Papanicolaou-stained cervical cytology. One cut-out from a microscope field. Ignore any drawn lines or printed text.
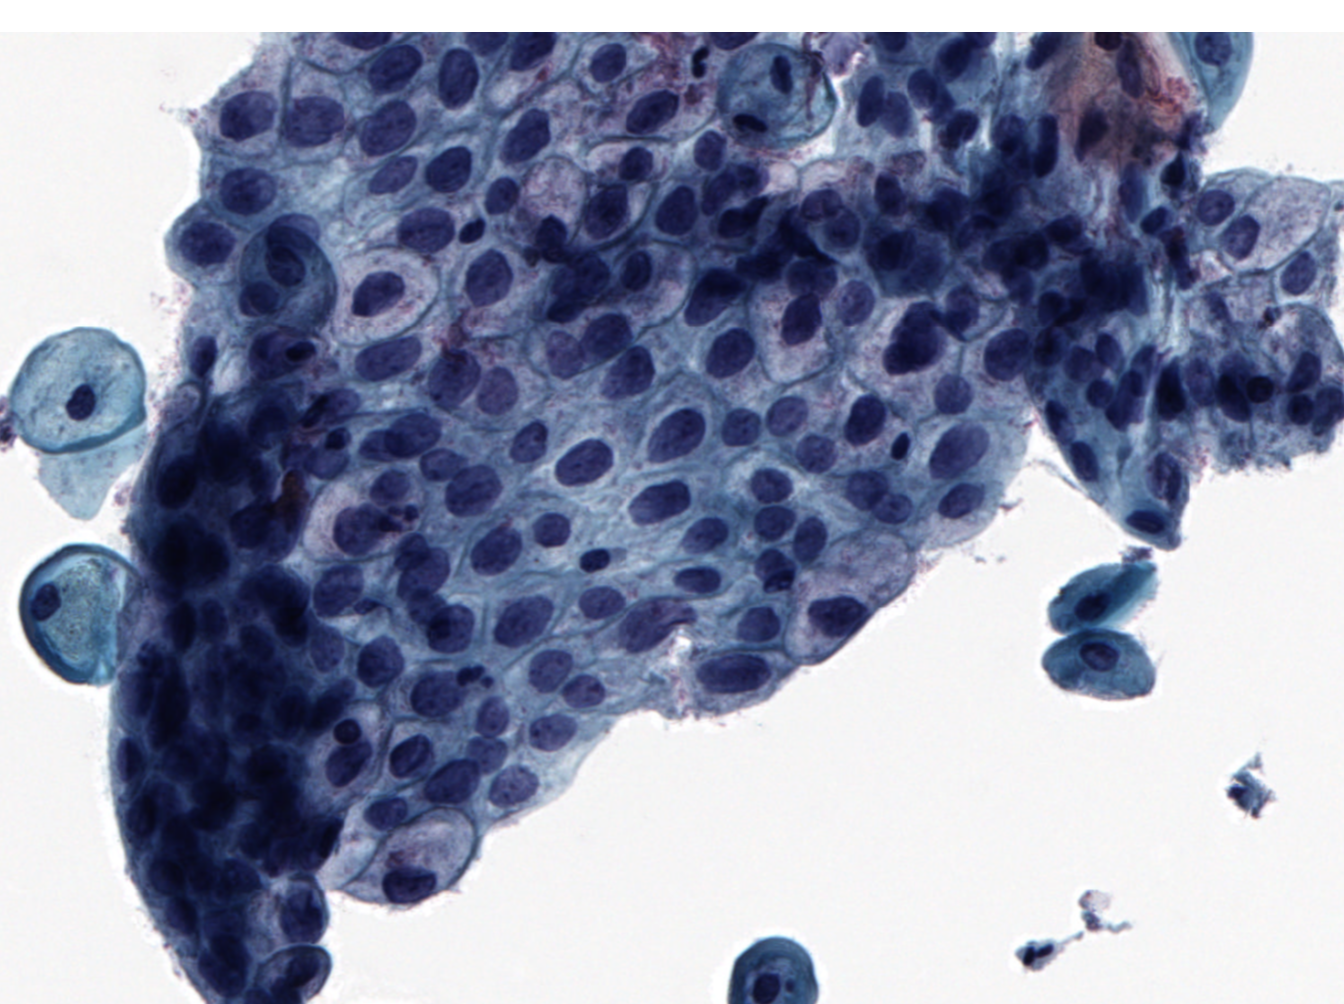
{"finding": "LSIL", "category": "epithelial cell abnormality, squamous"}